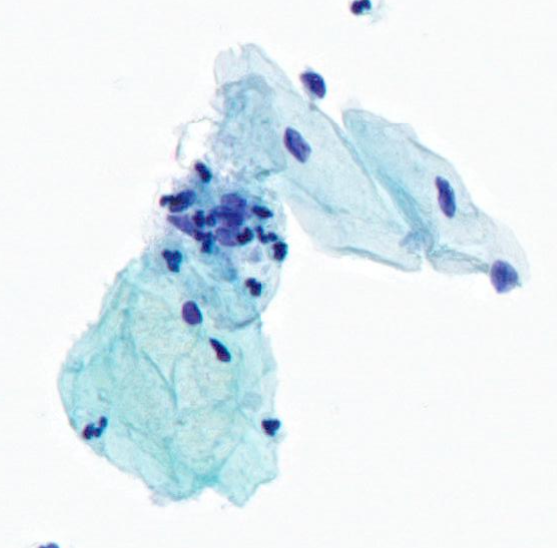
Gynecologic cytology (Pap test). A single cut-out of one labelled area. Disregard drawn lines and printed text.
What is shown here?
Superficial squamous cell(s). Category: normal cellular component.